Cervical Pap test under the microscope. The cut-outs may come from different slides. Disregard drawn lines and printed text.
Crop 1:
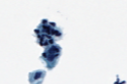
Finding: neutrophil(s)
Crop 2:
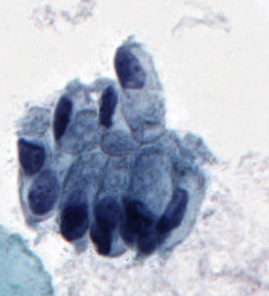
Finding: endocervical cell(s)
Category: normal cellular component
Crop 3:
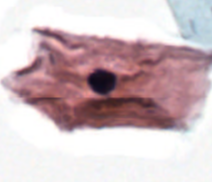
Finding: superficial squamous cell(s)
Category: normal cellular component
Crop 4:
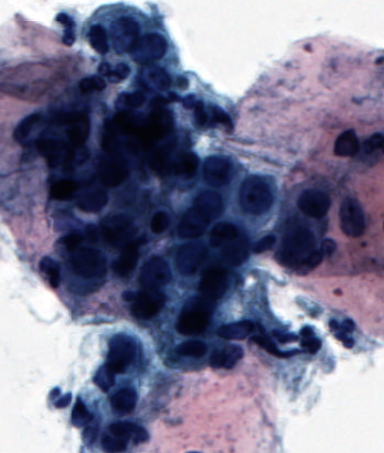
Finding: endocervical cell(s)
Category: normal cellular component
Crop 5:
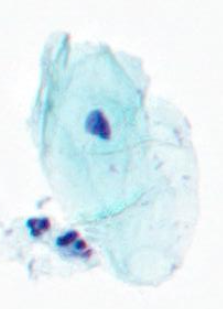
Finding: superficial squamous cell(s)
Category: normal cellular component
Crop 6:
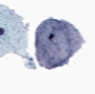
Finding: Gardnerella vaginalis (shift in flora suggestive of bacterial vaginosis)
Category: organism
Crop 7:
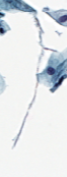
Finding: Candida spp.
Category: organism
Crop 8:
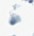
Finding: Trichomonas vaginalis
Category: organism